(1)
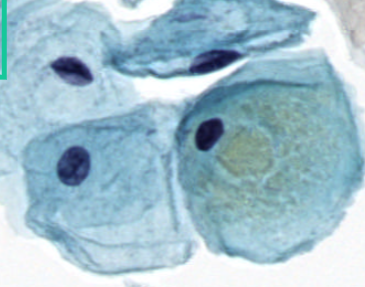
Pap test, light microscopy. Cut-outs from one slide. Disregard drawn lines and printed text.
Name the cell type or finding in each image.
Interpretation: intermediate squamous cell(s).
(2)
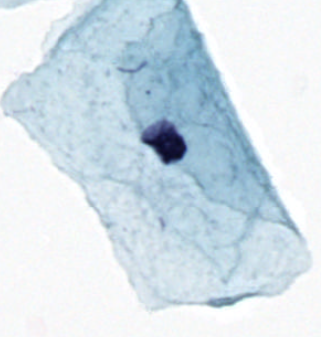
This shows intermediate squamous cell(s).
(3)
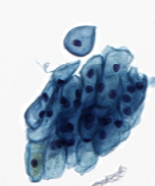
Seen here: atypical squamous cells of undetermined significance (ASC-US) (category: epithelial cell abnormality, squamous).
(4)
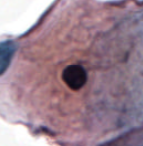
Seen here: superficial squamous cell(s) (category: normal cellular component).
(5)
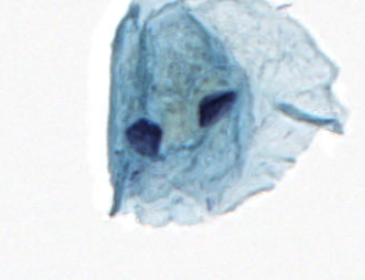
Interpretation: intermediate squamous cell(s).
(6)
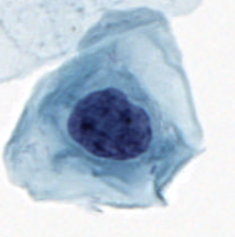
Interpretation: LSIL.